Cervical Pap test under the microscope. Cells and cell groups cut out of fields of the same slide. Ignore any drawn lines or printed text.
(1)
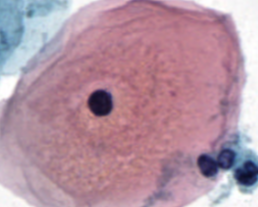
Finding: superficial squamous cell(s)
Category: normal cellular component
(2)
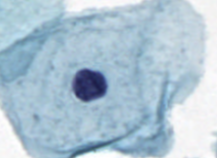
Finding: intermediate squamous cell(s)
Category: normal cellular component
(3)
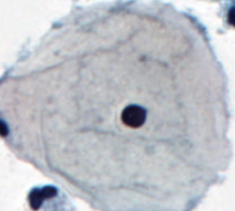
Finding: superficial squamous cell(s)
Category: normal cellular component
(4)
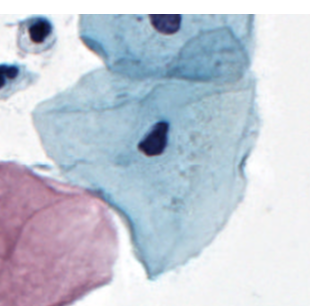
Finding: intermediate squamous cell(s)
Category: normal cellular component
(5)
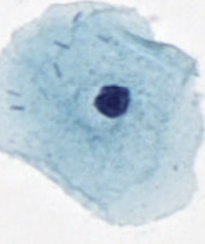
Finding: intermediate squamous cell(s)
Category: normal cellular component